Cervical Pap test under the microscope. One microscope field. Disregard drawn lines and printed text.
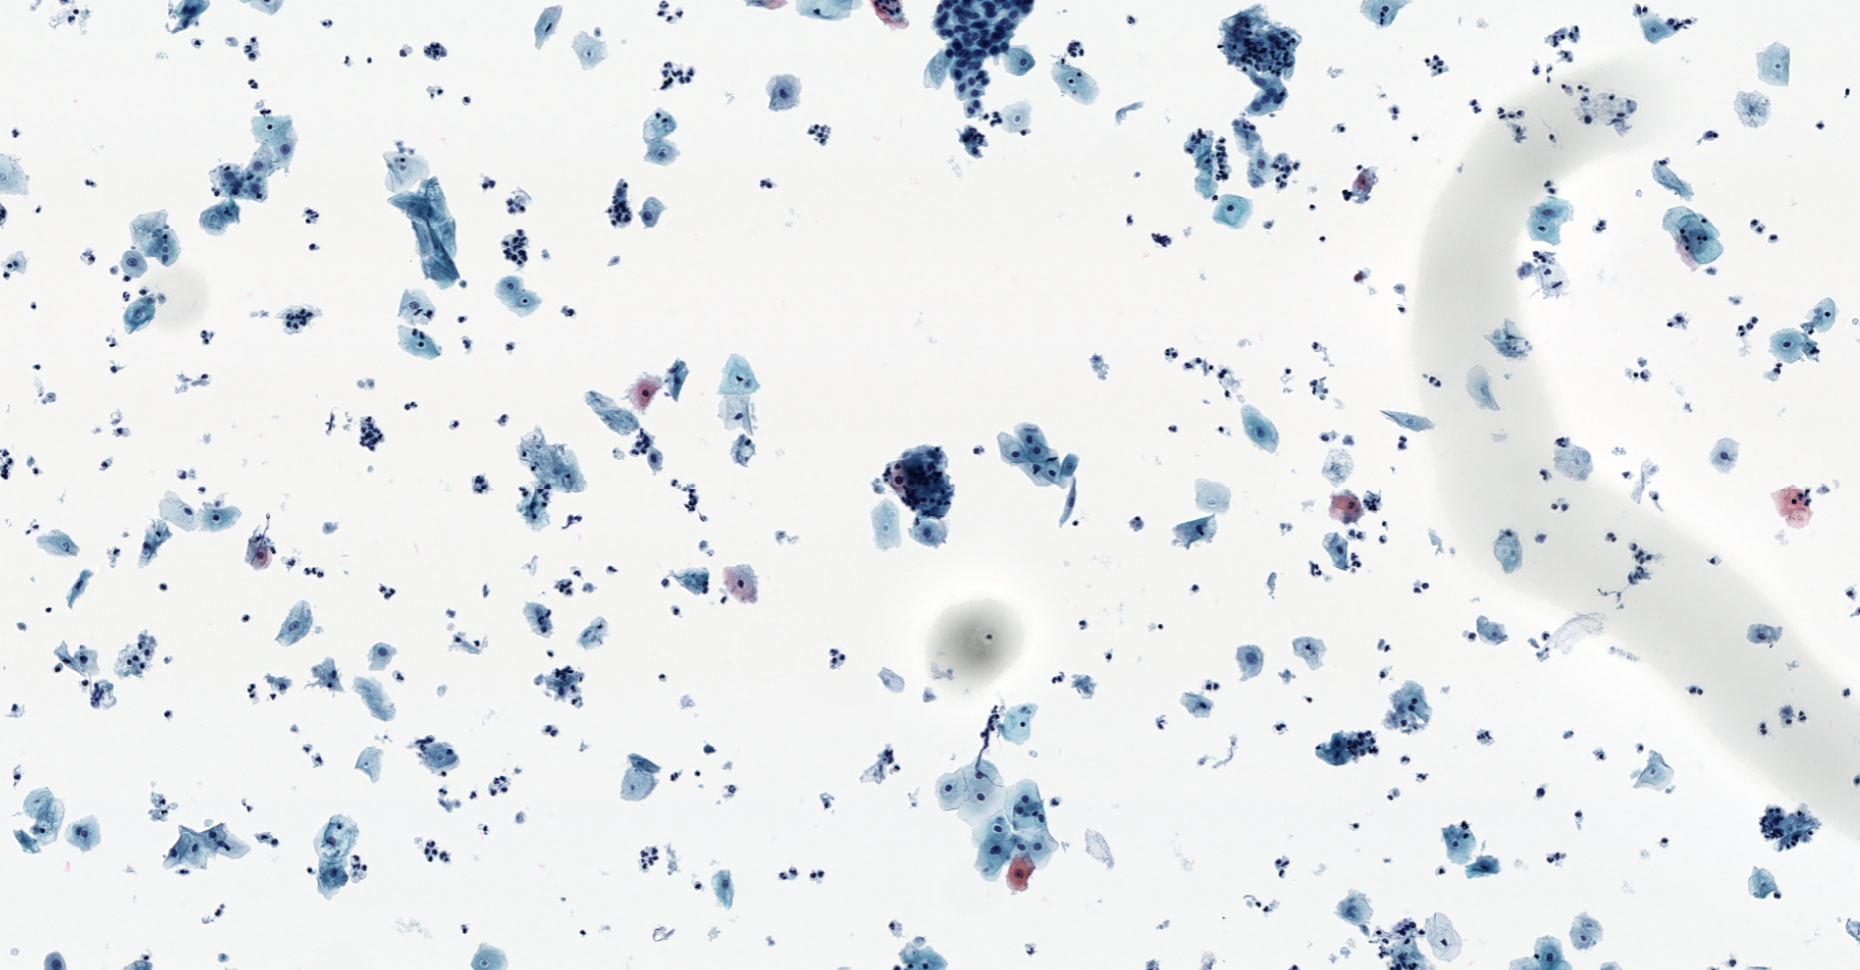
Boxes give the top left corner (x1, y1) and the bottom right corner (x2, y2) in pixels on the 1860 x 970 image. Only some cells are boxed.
1. Squamous metaplasia: x1=485, y1=268, x2=529, y2=312
2. Squamous metaplasia: x1=625, y1=184, x2=680, y2=253
3. Shift in flora suggestive of bacterial vaginosis: x1=702, y1=556, x2=774, y2=615
4. Squamous metaplasia: x1=1211, y1=623, x2=1281, y2=689